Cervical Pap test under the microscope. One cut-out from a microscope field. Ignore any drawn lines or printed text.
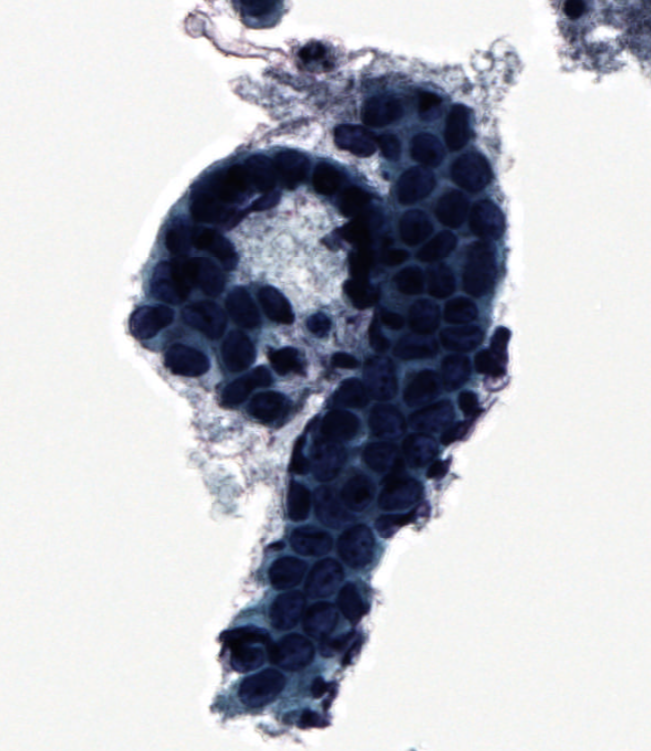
Seen here: atypical glandular cells, favor neoplastic (category: epithelial cell abnormality, glandular).